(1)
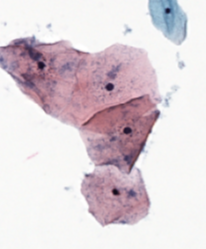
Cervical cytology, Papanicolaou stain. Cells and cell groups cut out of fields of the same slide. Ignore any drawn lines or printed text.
Interpretation: superficial squamous cell(s).
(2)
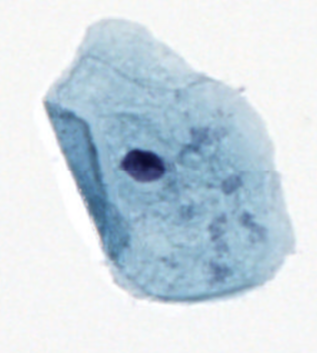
Interpretation: intermediate squamous cell(s).